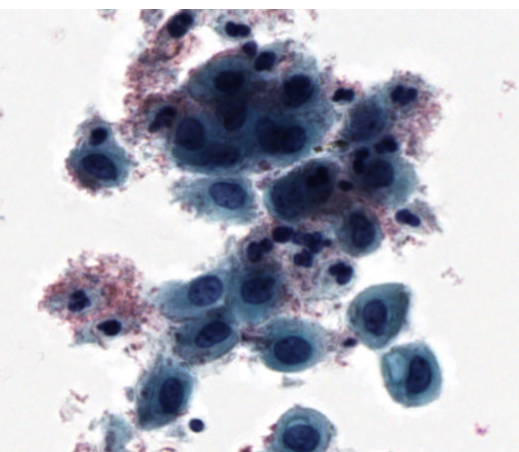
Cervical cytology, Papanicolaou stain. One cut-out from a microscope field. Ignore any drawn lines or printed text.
The finding here is basal cell(s).